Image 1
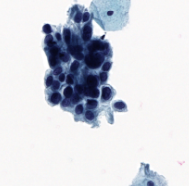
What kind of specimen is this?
Pap test, light microscopy.
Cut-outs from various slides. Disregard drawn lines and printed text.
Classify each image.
Interpretation: HSIL.
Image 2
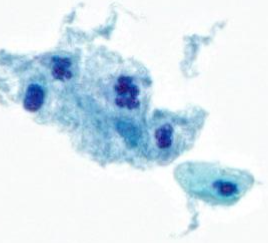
This shows polymorphonuclear neutrophil(s).
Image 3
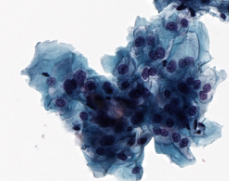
LSIL.
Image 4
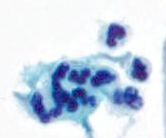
Read as polymorphonuclear neutrophil(s).
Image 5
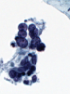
Interpretation: HSIL.
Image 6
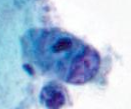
Endocervical cell(s).